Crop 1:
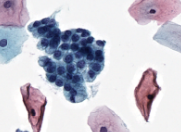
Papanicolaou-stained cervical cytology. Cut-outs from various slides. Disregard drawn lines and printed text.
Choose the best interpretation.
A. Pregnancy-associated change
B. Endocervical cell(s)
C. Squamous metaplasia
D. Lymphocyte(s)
B. Endocervical cell(s)
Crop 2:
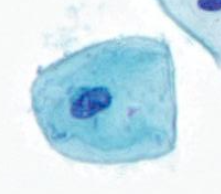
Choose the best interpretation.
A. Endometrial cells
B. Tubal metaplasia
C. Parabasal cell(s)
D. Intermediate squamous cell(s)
D. Intermediate squamous cell(s)
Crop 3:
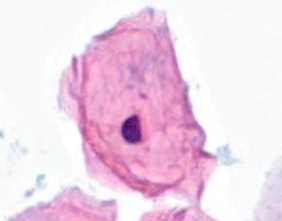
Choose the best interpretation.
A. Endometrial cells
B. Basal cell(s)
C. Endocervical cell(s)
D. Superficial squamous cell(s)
D. Superficial squamous cell(s)